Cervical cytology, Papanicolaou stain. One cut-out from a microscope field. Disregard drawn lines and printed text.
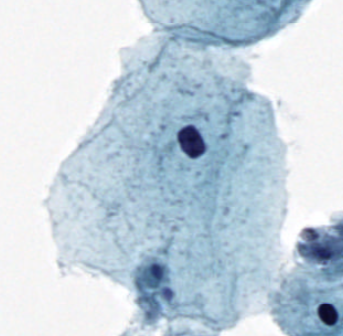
Shift in flora suggestive of bacterial vaginosis. Category: organism.